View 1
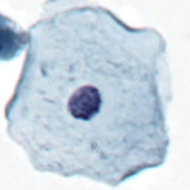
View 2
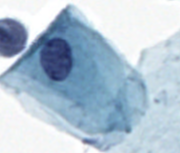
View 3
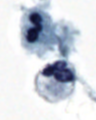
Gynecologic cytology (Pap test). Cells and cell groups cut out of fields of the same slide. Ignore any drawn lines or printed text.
View 1: intermediate squamous cell(s)
View 2: intermediate squamous cell(s)
View 3: polymorphonuclear neutrophil(s)